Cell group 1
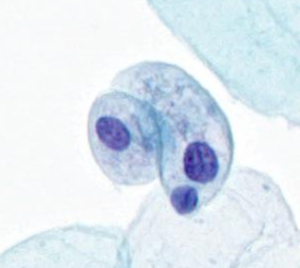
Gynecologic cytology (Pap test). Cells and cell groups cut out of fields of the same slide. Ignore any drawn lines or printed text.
This shows ASC-H.
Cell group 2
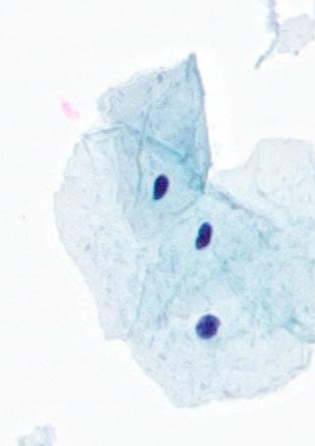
This shows superficial squamous cell(s).
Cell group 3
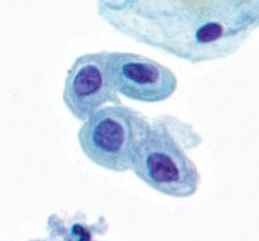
Read as ASC-H.
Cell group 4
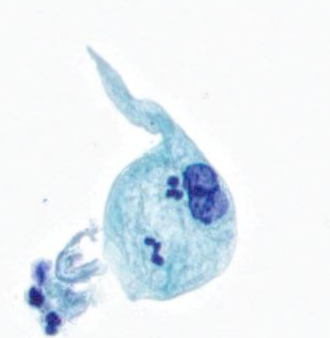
Seen here: atypical squamous cells of undetermined significance (ASC-US) (category: epithelial cell abnormality, squamous).
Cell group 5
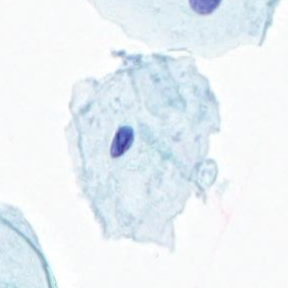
Read as intermediate squamous cell(s).